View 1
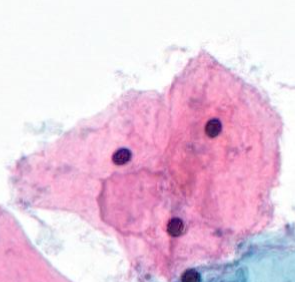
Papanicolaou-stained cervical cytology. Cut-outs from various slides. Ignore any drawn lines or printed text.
Finding: superficial squamous cell(s)
Category: normal cellular component
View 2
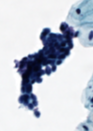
Finding: endometrial cells
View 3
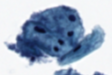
Finding: Gardnerella vaginalis
Category: organism